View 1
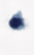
Pap test, light microscopy.
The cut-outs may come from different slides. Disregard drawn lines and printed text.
Squamous metaplasia.
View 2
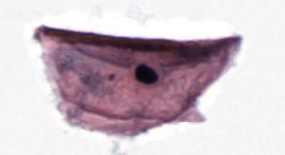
Seen here: superficial squamous cell(s) (category: normal cellular component).
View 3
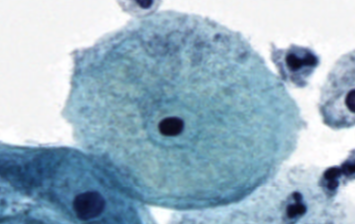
This shows superficial squamous cell(s).